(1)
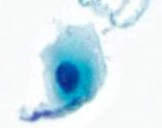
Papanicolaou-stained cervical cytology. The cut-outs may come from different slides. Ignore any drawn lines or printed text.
Squamous metaplasia. Category: non-neoplastic finding.
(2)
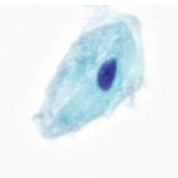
Intermediate squamous cell(s). Category: normal cellular component.
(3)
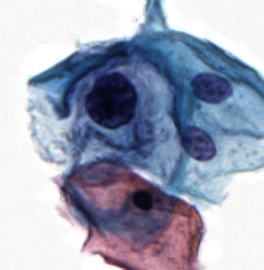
Low-grade squamous intraepithelial lesion (LSIL).
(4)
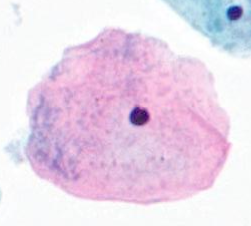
The finding here is superficial squamous cell(s).